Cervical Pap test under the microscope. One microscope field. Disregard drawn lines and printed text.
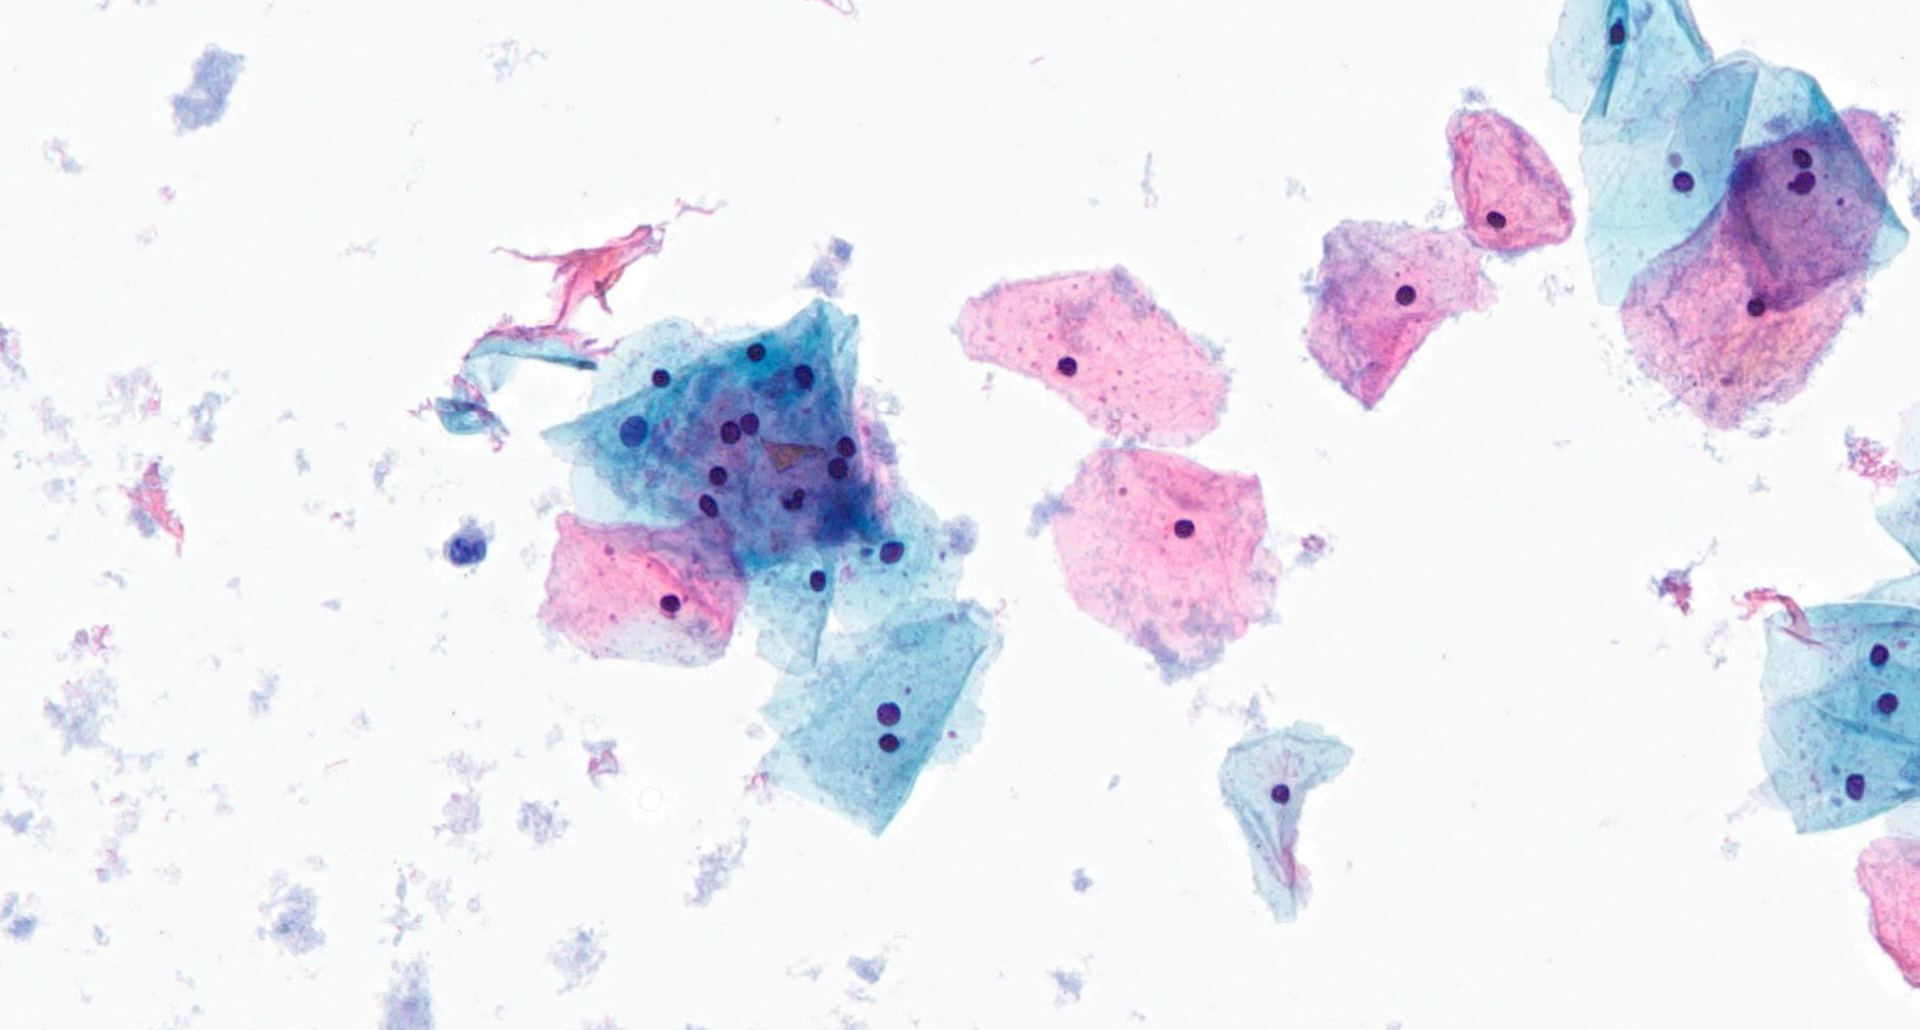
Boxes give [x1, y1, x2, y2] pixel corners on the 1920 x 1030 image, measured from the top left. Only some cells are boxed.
Superficial squamous cell(s) at [532, 499, 751, 694]
Gardnerella vaginalis (shift in flora suggestive of bacterial vaginosis) at [919, 244, 1254, 480]
Superficial squamous cell(s) at [998, 428, 1292, 700]
Gardnerella vaginalis (shift in flora suggestive of bacterial vaginosis) at [1288, 85, 1582, 425]